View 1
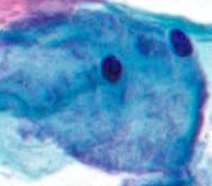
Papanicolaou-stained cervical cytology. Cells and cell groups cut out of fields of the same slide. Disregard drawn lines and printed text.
Finding: Gardnerella vaginalis
Category: organism
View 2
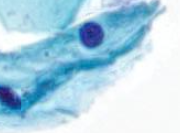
Finding: intermediate squamous cell(s)
Category: normal cellular component
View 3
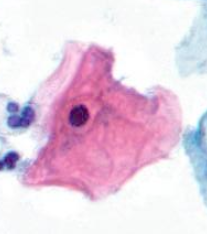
Finding: superficial squamous cell(s)
Category: normal cellular component